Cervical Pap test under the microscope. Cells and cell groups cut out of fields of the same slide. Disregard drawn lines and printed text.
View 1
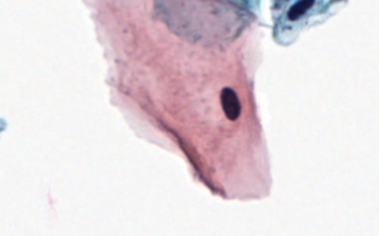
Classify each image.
Seen here: superficial squamous cell(s) (category: normal cellular component).
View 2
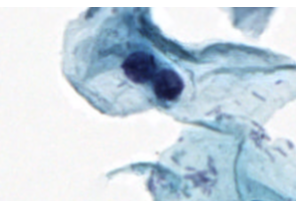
The finding here is atypical squamous cells of undetermined significance (ASC-US).
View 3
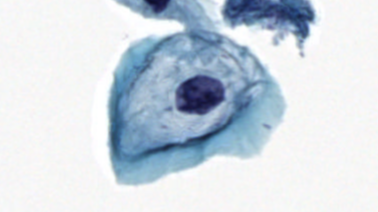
This shows LSIL.
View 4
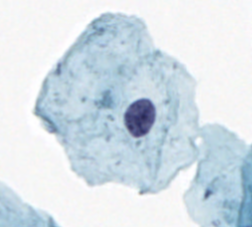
Seen here: intermediate squamous cell(s) (category: normal cellular component).
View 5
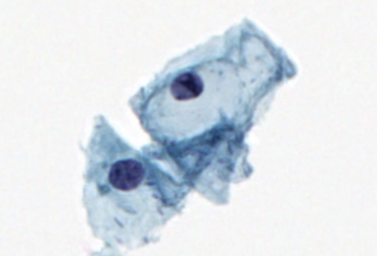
Read as intermediate squamous cell(s).